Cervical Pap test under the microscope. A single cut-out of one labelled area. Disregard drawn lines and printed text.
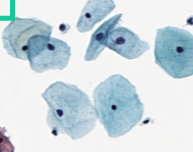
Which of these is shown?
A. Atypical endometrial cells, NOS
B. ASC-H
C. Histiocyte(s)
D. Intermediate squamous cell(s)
D. Intermediate squamous cell(s)